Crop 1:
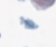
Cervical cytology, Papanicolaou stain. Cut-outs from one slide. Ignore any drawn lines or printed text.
Finding: Trichomonas vaginalis
Category: organism
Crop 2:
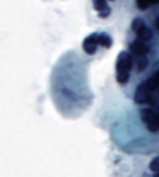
Finding: Trichomonas vaginalis
Category: organism
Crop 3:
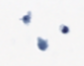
Finding: Trichomonas vaginalis
Category: organism
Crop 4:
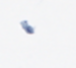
Finding: Trichomonas vaginalis
Category: organism